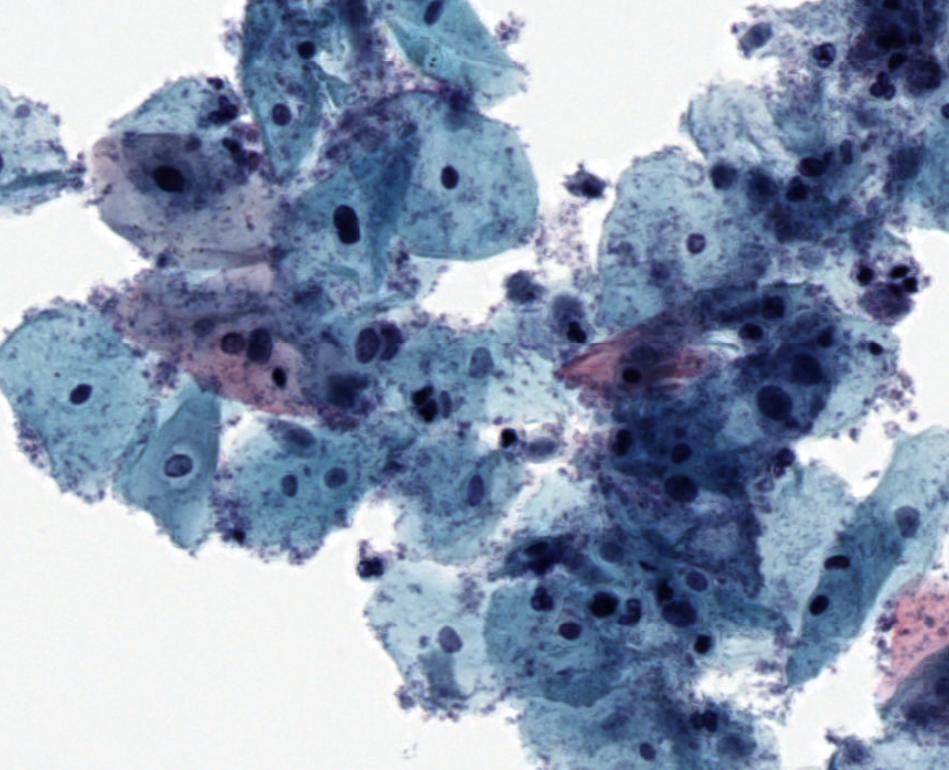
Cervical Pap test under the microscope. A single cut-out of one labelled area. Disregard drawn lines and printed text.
Interpretation: Gardnerella vaginalis.